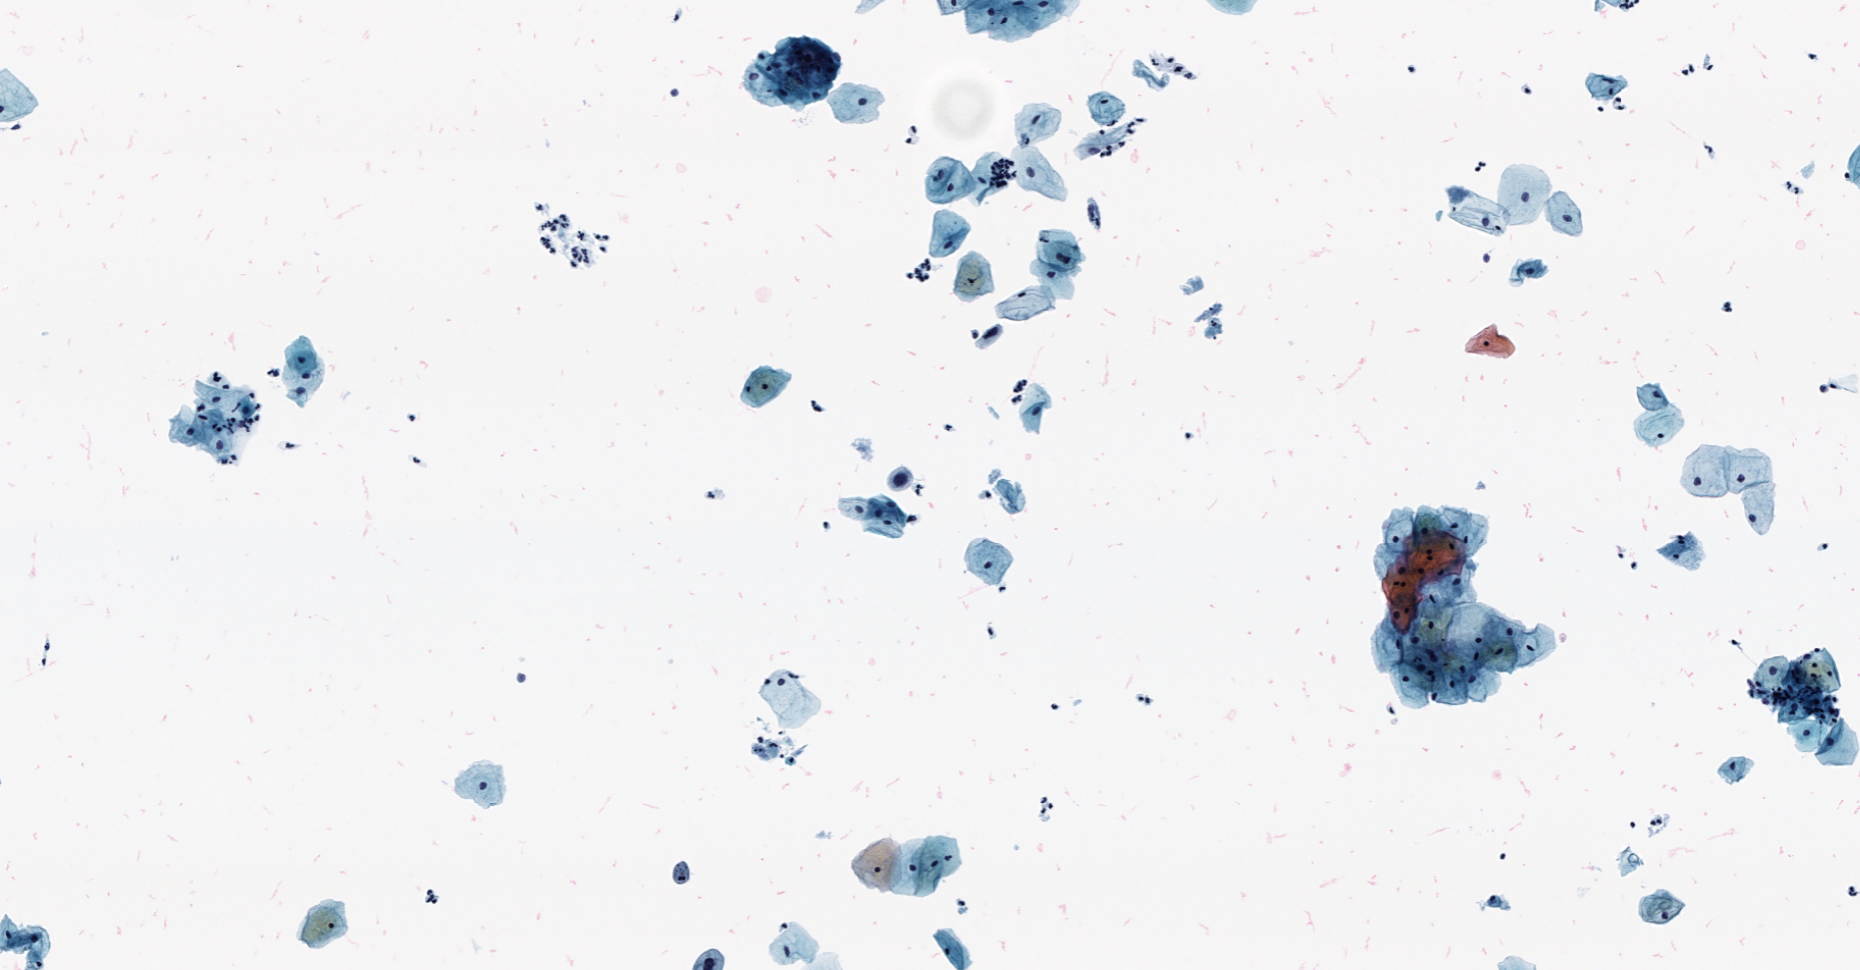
Cervical cytology, Papanicolaou stain.
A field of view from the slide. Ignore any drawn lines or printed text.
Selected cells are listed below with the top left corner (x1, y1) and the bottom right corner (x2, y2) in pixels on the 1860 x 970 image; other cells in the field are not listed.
Pregnancy-associated change at x1=731, y1=350, x2=817, y2=412
ASC-H at x1=881, y1=449, x2=940, y2=501
Pregnancy-associated change at x1=933, y1=237, x2=1025, y2=306